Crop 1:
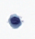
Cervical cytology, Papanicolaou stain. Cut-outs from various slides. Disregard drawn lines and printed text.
The finding here is ASC-H.
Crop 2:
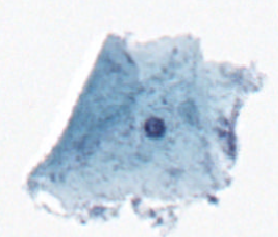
The finding here is intermediate squamous cell(s).
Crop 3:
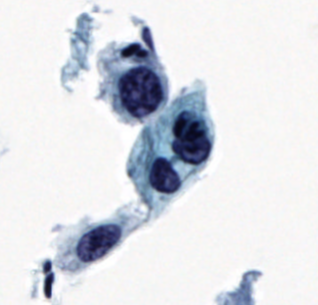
The finding here is ASC-H.
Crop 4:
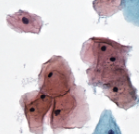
Interpretation: superficial squamous cell(s).
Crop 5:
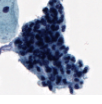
This shows neutrophil(s).
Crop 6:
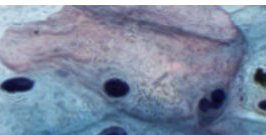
The finding here is superficial squamous cell(s).
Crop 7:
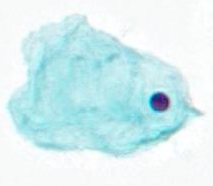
Read as superficial squamous cell(s).
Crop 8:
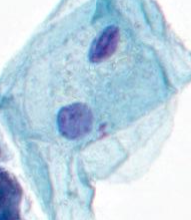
Interpretation: intermediate squamous cell(s).